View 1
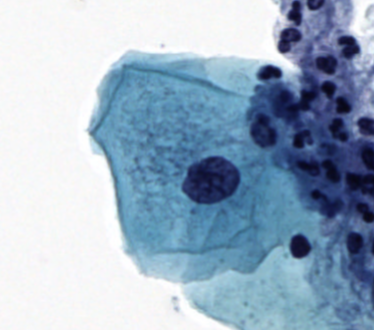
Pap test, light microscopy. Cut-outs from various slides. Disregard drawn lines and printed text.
Finding: atypical squamous cells of undetermined significance (ASC-US)
Category: epithelial cell abnormality, squamous
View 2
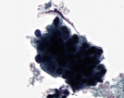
Finding: HSIL
Category: epithelial cell abnormality, squamous
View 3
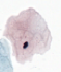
Finding: superficial squamous cell(s)
Category: normal cellular component
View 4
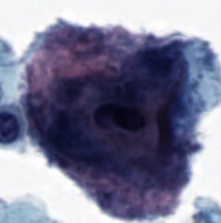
Finding: shift in flora suggestive of bacterial vaginosis
Category: organism